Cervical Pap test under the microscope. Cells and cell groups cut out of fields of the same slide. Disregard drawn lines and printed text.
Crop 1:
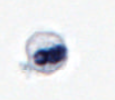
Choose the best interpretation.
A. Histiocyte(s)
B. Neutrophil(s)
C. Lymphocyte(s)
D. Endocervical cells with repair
B. Neutrophil(s)
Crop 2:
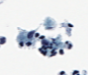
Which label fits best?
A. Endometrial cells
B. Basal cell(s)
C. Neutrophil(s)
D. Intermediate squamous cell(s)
C. Neutrophil(s)